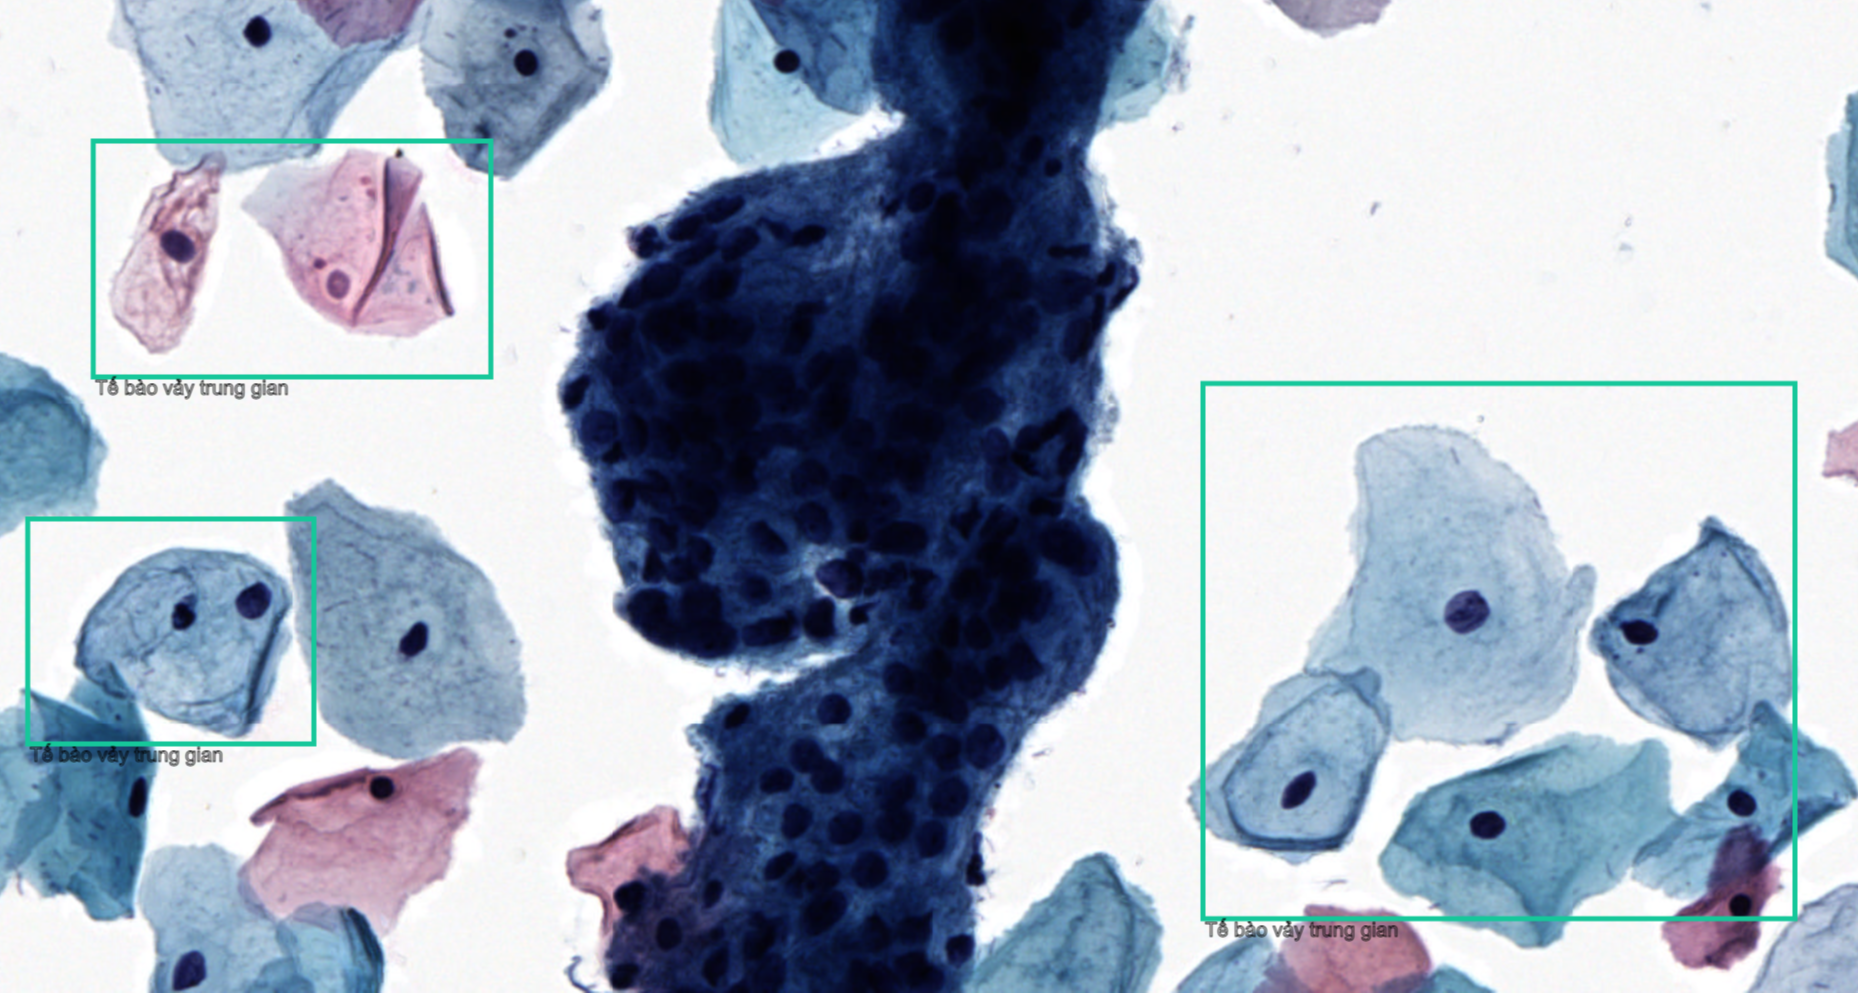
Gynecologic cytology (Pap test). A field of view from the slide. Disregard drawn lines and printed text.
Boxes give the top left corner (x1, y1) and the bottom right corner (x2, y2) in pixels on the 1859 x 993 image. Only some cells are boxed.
Intermediate squamous cell(s) at x1=28, y1=519, x2=314, y2=744
Intermediate squamous cell(s) at x1=1203, y1=384, x2=1795, y2=919